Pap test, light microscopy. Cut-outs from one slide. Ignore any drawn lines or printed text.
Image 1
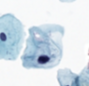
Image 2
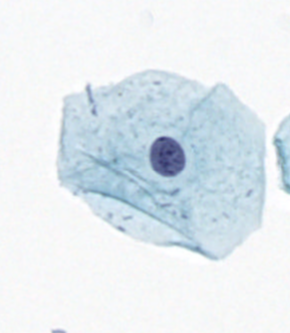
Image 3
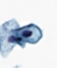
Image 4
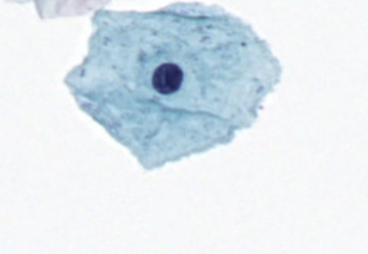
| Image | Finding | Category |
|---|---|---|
| 1 | atypical squamous cells of undetermined significance (ASC-US) | epithelial cell abnormality, squamous |
| 2 | intermediate squamous cell(s) | normal cellular component |
| 3 | atypical squamous cells of undetermined significance (ASC-US) | epithelial cell abnormality, squamous |
| 4 | intermediate squamous cell(s) | normal cellular component |